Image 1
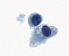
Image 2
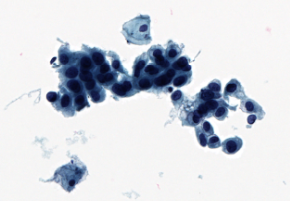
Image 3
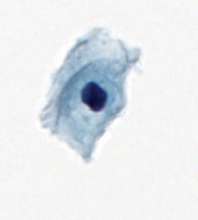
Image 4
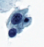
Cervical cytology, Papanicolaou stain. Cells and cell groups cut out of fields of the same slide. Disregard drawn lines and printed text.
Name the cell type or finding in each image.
Image 1: squamous metaplasia
Image 2: squamous metaplasia
Image 3: intermediate squamous cell(s)
Image 4: squamous metaplasia